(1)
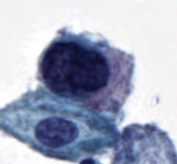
Cervical Pap test under the microscope.
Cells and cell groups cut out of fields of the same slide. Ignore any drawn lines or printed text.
Finding: ASC-H
Category: epithelial cell abnormality, squamous
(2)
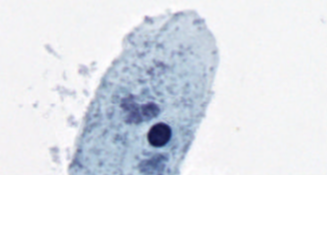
Finding: intermediate squamous cell(s)
Category: normal cellular component
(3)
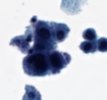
Finding: ASC-H
Category: epithelial cell abnormality, squamous